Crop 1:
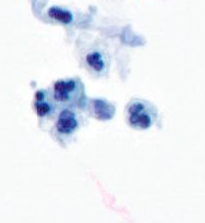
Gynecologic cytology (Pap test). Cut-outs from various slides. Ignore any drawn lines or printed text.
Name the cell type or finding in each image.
Interpretation: neutrophil(s).
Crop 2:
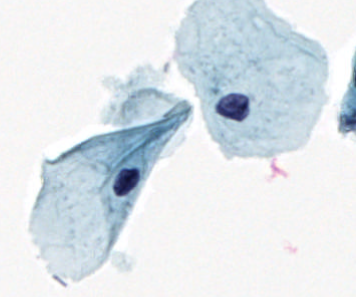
Read as intermediate squamous cell(s).
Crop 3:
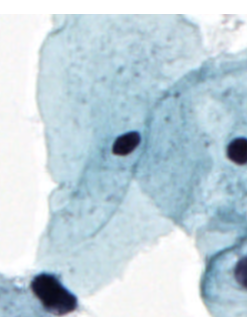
Read as superficial squamous cell(s).
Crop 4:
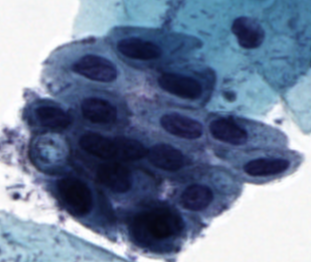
Interpretation: squamous metaplasia.